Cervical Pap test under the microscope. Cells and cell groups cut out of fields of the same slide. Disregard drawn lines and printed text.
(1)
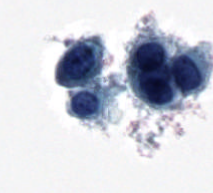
Read as high-grade squamous intraepithelial lesion (HSIL).
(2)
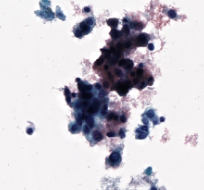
ASC-H. Category: epithelial cell abnormality, squamous.
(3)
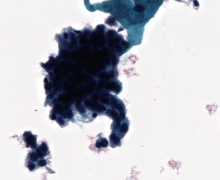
The finding here is ASC-H.
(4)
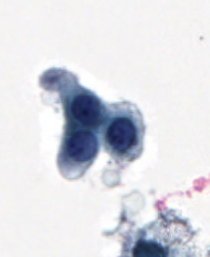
Seen here: ASC-H (category: epithelial cell abnormality, squamous).
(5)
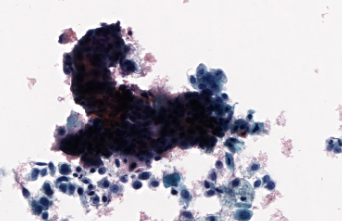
Interpretation: squamous cell carcinoma.
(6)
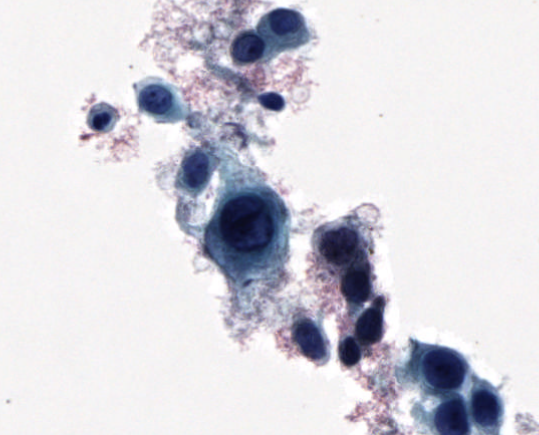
Read as squamous cell carcinoma.